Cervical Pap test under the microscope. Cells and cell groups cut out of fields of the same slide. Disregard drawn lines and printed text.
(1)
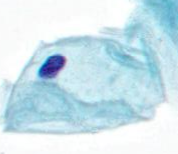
The finding here is superficial squamous cell(s).
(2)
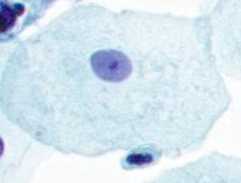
Intermediate squamous cell(s).
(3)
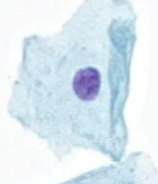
The finding here is intermediate squamous cell(s).
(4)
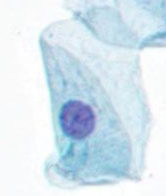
Intermediate squamous cell(s).
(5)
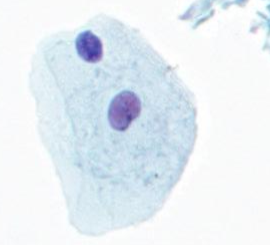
Read as intermediate squamous cell(s).
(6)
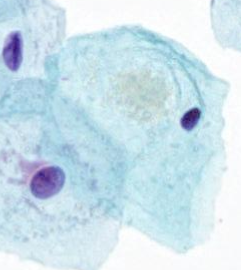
Seen here: intermediate squamous cell(s) (category: normal cellular component).